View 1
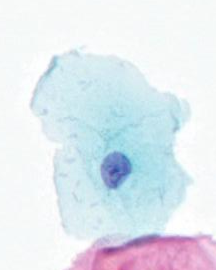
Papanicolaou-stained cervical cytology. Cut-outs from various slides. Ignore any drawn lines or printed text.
The finding here is intermediate squamous cell(s).
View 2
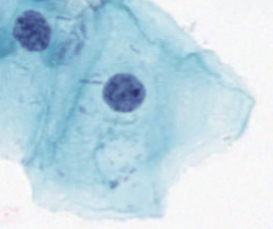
This shows intermediate squamous cell(s).